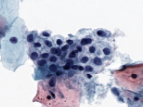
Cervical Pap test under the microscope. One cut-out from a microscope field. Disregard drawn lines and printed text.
Finding: endocervical glandular cell(s)
Category: normal cellular component